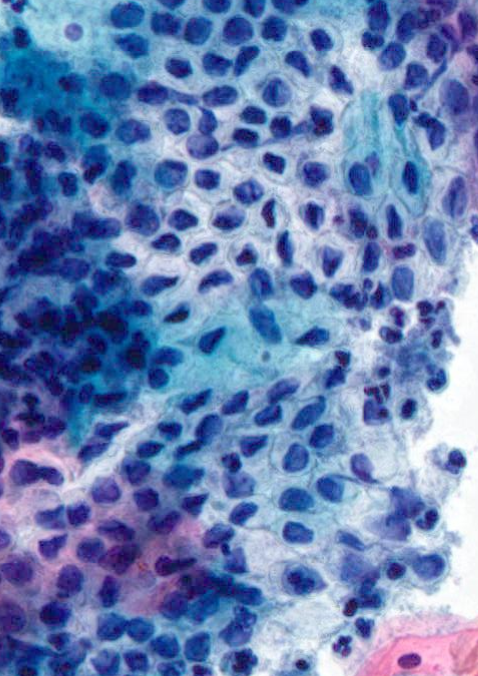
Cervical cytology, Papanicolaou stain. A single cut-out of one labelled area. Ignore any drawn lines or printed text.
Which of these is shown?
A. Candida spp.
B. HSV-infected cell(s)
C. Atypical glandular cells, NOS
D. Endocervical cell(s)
D. Endocervical cell(s)